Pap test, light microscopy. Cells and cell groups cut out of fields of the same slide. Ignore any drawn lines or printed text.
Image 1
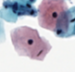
{"finding": "superficial squamous cell(s)", "category": "normal cellular component"}
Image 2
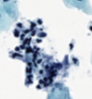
{"finding": "neutrophil(s)"}
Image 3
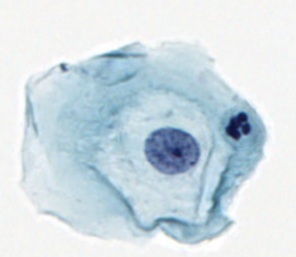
{"finding": "intermediate squamous cell(s)", "category": "normal cellular component"}
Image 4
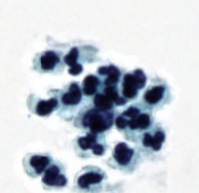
{"finding": "neutrophil(s)"}
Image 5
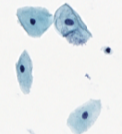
{"finding": "superficial squamous cell(s)", "category": "normal cellular component"}